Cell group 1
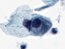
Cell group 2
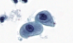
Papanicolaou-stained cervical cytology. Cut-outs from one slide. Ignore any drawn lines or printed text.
Cell group 1: low-grade squamous intraepithelial lesion (LSIL)
Cell group 2: squamous metaplasia